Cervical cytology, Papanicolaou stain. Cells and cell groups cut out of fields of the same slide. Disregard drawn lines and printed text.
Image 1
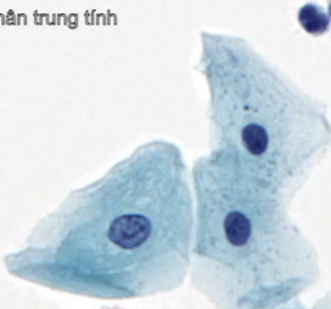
This shows intermediate squamous cell(s).
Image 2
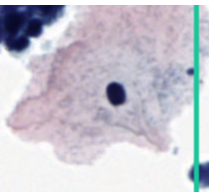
Interpretation: superficial squamous cell(s).
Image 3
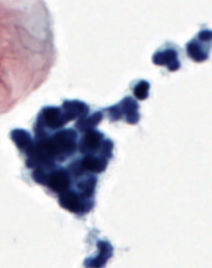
This shows polymorphonuclear neutrophil(s).